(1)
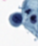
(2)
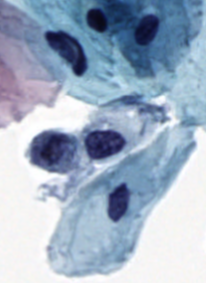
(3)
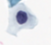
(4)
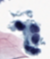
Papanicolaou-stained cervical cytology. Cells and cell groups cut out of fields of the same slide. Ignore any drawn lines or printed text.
Image 1: atypical squamous cells, cannot exclude HSIL (ASC-H)
Image 2: atypical squamous cells, cannot exclude HSIL (ASC-H)
Image 3: low-grade squamous intraepithelial lesion (LSIL)
Image 4: high-grade squamous intraepithelial lesion (HSIL)